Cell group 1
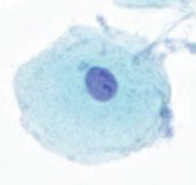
Cervical cytology, Papanicolaou stain.
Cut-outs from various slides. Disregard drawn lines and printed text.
{"finding": "intermediate squamous cell(s)", "category": "normal cellular component"}
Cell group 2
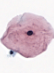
{"finding": "superficial squamous cell(s)", "category": "normal cellular component"}
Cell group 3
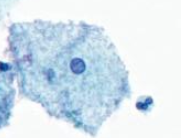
{"finding": "Gardnerella vaginalis", "category": "organism"}
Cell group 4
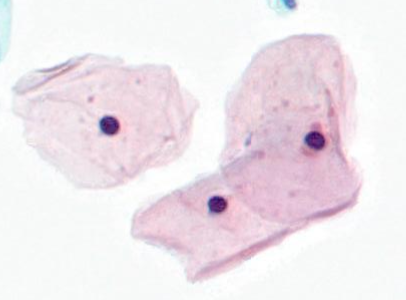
{"finding": "superficial squamous cell(s)", "category": "normal cellular component"}
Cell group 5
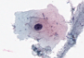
{"finding": "superficial squamous cell(s)", "category": "normal cellular component"}
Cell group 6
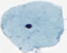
{"finding": "superficial squamous cell(s)", "category": "normal cellular component"}
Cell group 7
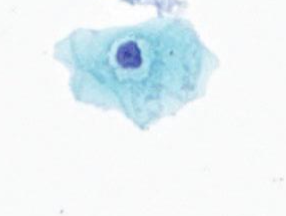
{"finding": "squamous cell(s) with a perinuclear halo"}
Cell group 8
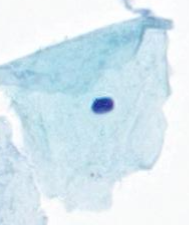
{"finding": "superficial squamous cell(s)", "category": "normal cellular component"}